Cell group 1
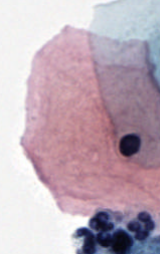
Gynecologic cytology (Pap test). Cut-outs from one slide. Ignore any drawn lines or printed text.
Superficial squamous cell(s). Category: normal cellular component.
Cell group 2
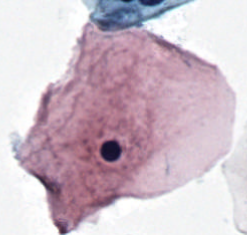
The finding here is superficial squamous cell(s).
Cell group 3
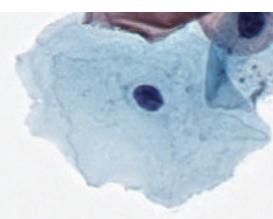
The finding here is intermediate squamous cell(s).